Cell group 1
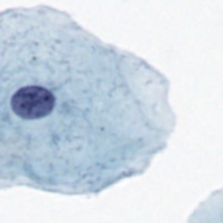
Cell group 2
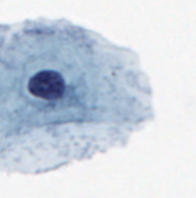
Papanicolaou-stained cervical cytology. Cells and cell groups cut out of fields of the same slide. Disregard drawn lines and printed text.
Cell group 1: intermediate squamous cell(s)
Cell group 2: intermediate squamous cell(s)